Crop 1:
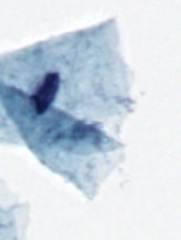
Cervical Pap test under the microscope.
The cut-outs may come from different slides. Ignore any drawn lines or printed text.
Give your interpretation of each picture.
Superficial squamous cell(s). Category: normal cellular component.
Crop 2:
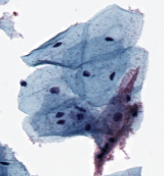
Seen here: intermediate squamous cell(s) (category: normal cellular component).
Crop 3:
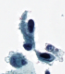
The finding here is HSIL.